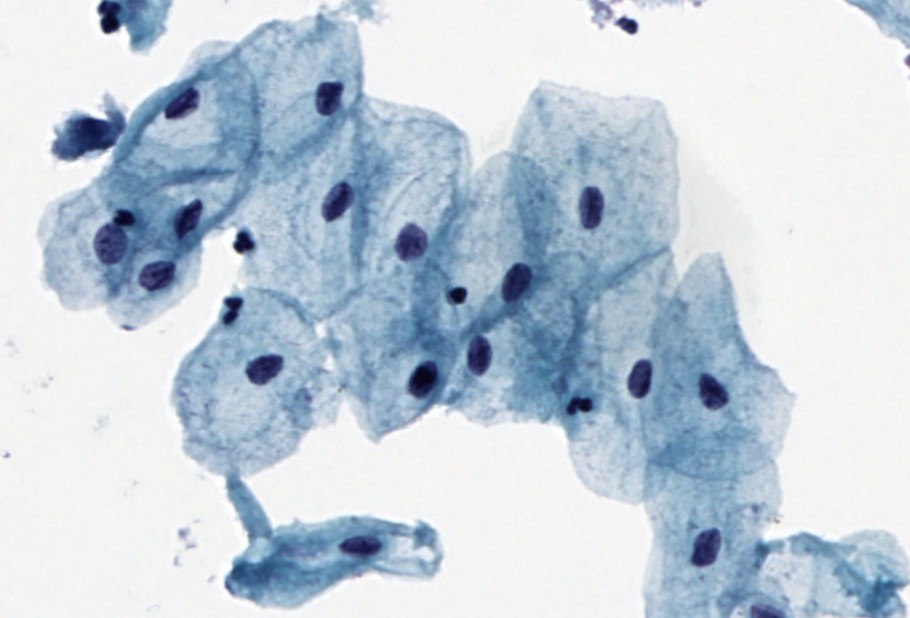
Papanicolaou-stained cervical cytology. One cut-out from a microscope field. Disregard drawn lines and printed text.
The finding here is intermediate squamous cell(s).